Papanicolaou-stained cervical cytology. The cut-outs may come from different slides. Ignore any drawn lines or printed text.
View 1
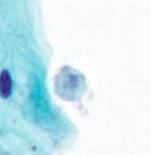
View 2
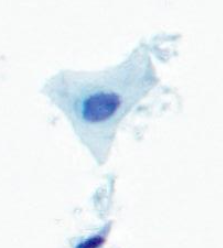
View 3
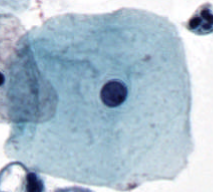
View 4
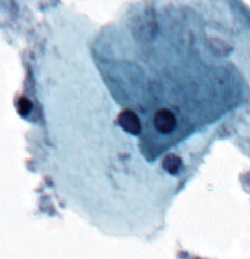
View 1: Trichomonas vaginalis
View 2: squamous metaplasia
View 3: intermediate squamous cell(s)
View 4: intermediate squamous cell(s)